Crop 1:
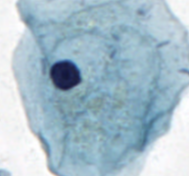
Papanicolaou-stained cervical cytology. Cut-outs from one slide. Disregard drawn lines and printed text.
Finding: superficial squamous cell(s)
Category: normal cellular component
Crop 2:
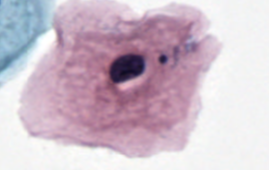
Finding: superficial squamous cell(s)
Category: normal cellular component
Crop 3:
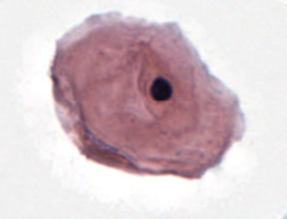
Finding: superficial squamous cell(s)
Category: normal cellular component
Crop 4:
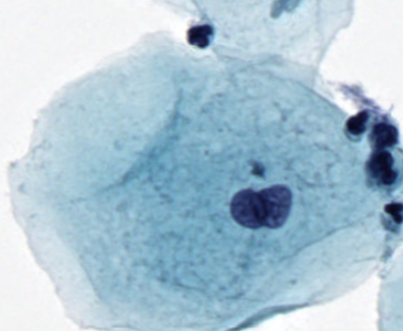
Finding: intermediate squamous cell(s)
Category: normal cellular component